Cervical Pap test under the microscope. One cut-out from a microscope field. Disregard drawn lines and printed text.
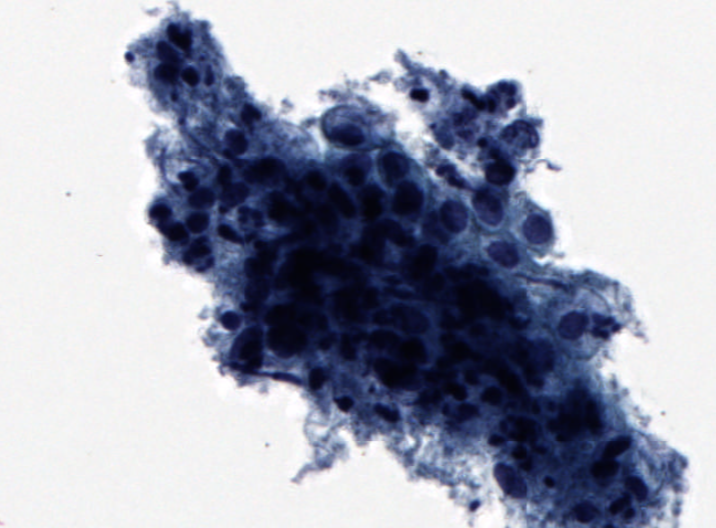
The finding here is parabasal cell(s).